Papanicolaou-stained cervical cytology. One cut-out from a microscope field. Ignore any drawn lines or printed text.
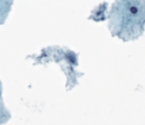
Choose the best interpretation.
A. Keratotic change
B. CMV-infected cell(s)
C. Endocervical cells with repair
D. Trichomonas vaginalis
D. Trichomonas vaginalis